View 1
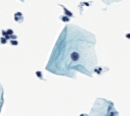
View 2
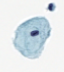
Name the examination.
Cervical Pap test under the microscope.
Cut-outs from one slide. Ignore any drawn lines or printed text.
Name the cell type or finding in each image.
View 1: intermediate squamous cell(s)
View 2: intermediate squamous cell(s)